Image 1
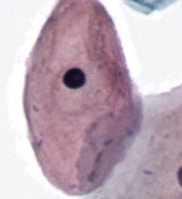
Cervical cytology, Papanicolaou stain.
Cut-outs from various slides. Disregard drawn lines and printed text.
Finding: superficial squamous cell(s)
Category: normal cellular component
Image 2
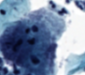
Finding: Gardnerella vaginalis (shift in flora suggestive of bacterial vaginosis)
Category: organism
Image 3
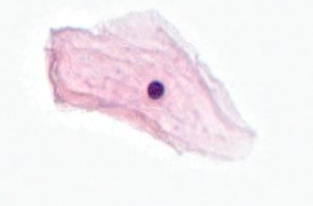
Finding: superficial squamous cell(s)
Category: normal cellular component
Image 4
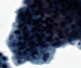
Finding: polymorphonuclear neutrophil(s)
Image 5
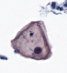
Finding: superficial squamous cell(s)
Category: normal cellular component
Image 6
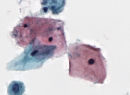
Finding: superficial squamous cell(s)
Category: normal cellular component